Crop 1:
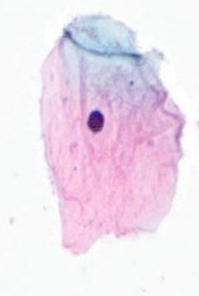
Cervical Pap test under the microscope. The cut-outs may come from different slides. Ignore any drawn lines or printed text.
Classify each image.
Superficial squamous cell(s). Category: normal cellular component.
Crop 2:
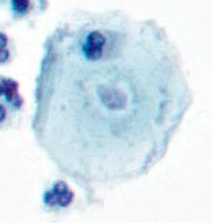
Interpretation: superficial squamous cell(s).
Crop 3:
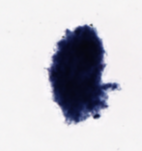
Interpretation: bacteria morphologically consistent with Actinomyces spp.